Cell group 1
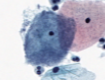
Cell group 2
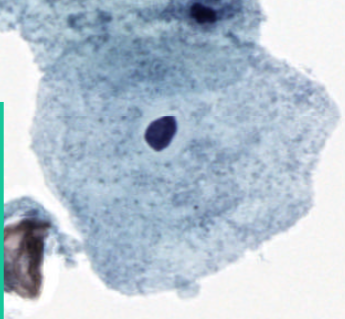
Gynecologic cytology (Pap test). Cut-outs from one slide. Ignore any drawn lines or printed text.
Cell group 1: shift in flora suggestive of bacterial vaginosis
Cell group 2: shift in flora suggestive of bacterial vaginosis